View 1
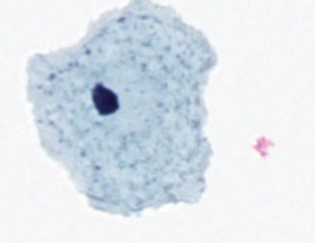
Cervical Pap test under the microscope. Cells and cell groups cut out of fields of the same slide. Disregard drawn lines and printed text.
This shows superficial squamous cell(s).
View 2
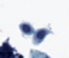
Squamous metaplasia. Category: non-neoplastic finding.
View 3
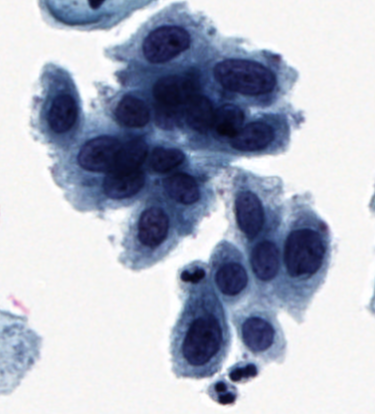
This shows squamous metaplasia.
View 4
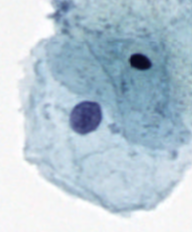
Interpretation: intermediate squamous cell(s).
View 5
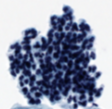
Interpretation: polymorphonuclear neutrophil(s).